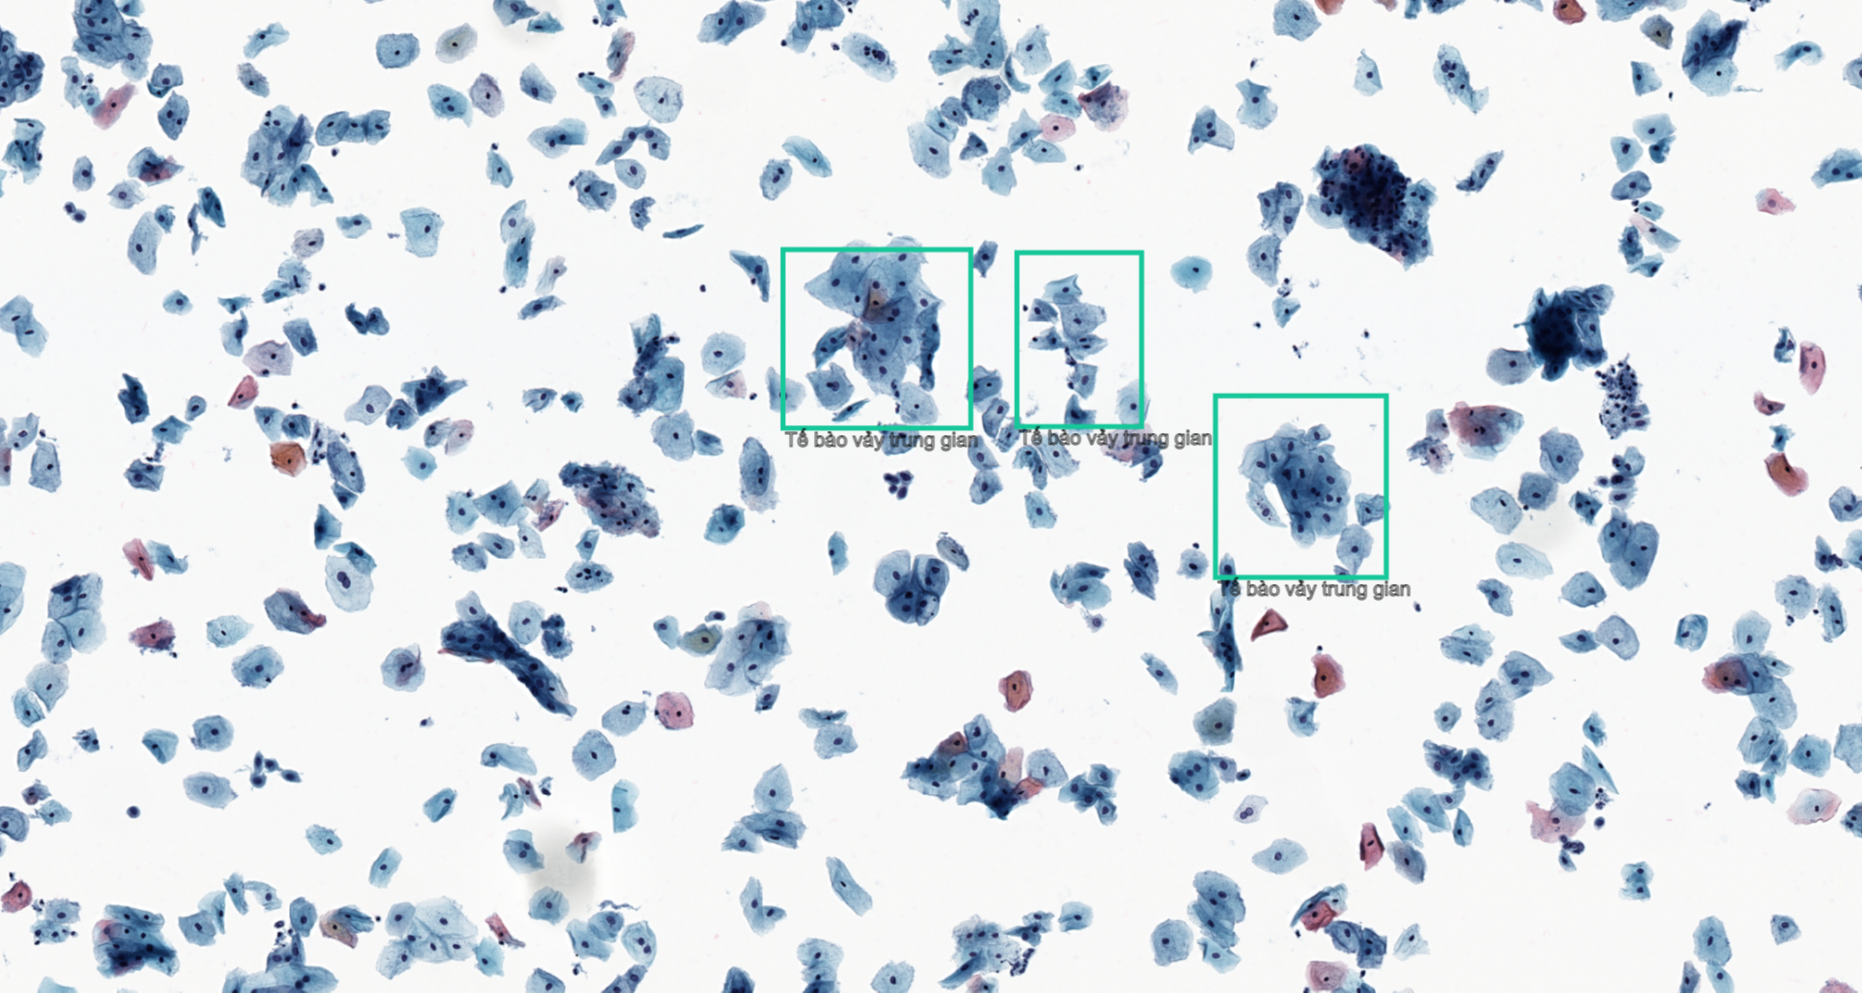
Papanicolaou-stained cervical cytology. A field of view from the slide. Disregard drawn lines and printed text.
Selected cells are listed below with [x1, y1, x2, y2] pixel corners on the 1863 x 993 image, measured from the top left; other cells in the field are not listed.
1. Intermediate squamous cell(s): [226, 92, 413, 216]
2. Intermediate squamous cell(s): [680, 596, 802, 709]
3. Intermediate squamous cell(s): [784, 250, 971, 429]
4. Intermediate squamous cell(s): [859, 529, 996, 636]
5. Intermediate squamous cell(s): [882, 41, 1051, 201]
6. Intermediate squamous cell(s): [1216, 396, 1387, 578]
7. Intermediate squamous cell(s): [1468, 466, 1685, 661]